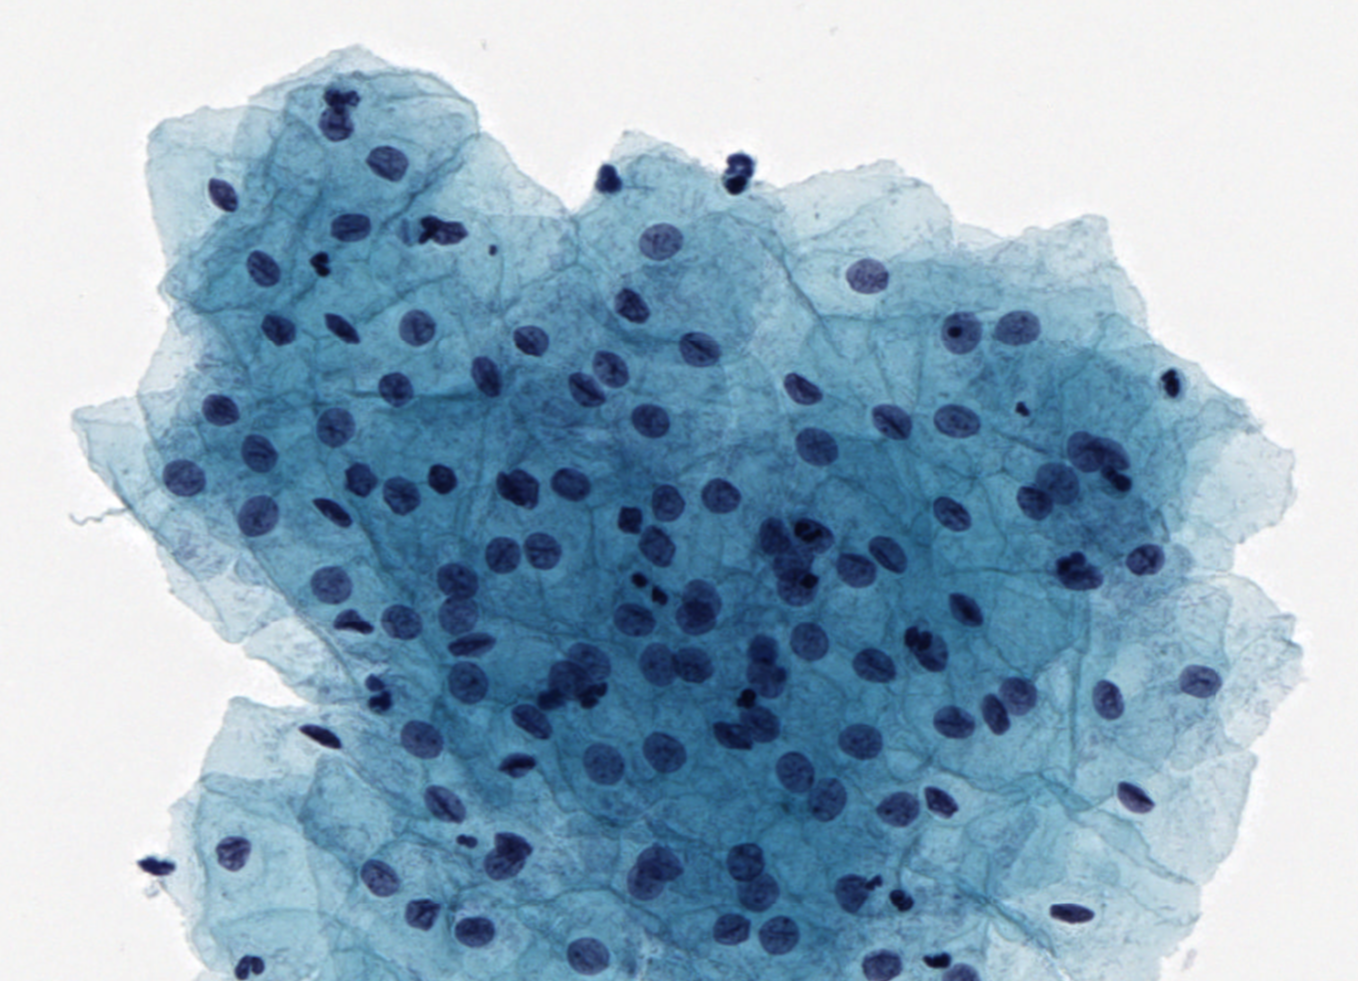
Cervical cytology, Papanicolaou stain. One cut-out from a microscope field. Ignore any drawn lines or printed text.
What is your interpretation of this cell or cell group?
Interpretation: intermediate squamous cell(s).